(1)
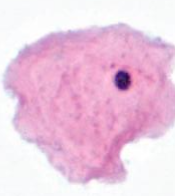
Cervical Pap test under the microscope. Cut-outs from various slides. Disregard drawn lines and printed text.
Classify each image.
Superficial squamous cell(s).
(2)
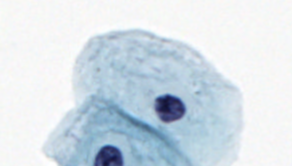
Interpretation: intermediate squamous cell(s).